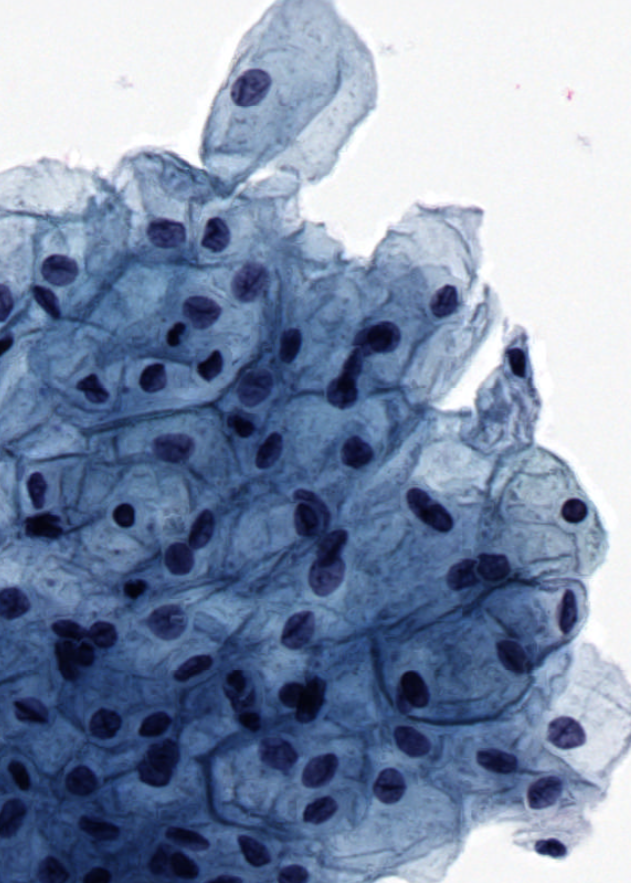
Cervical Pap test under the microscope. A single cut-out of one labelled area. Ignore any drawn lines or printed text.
The finding here is intermediate squamous cell(s).